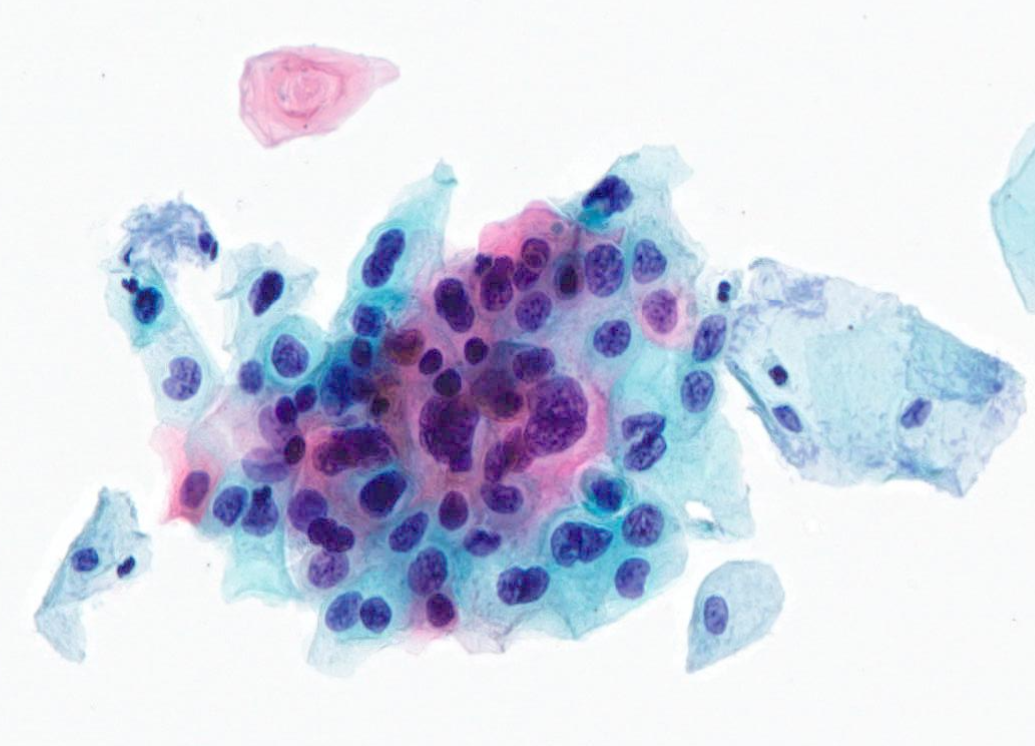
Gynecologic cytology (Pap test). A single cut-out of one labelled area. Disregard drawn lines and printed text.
This shows ASC-US.